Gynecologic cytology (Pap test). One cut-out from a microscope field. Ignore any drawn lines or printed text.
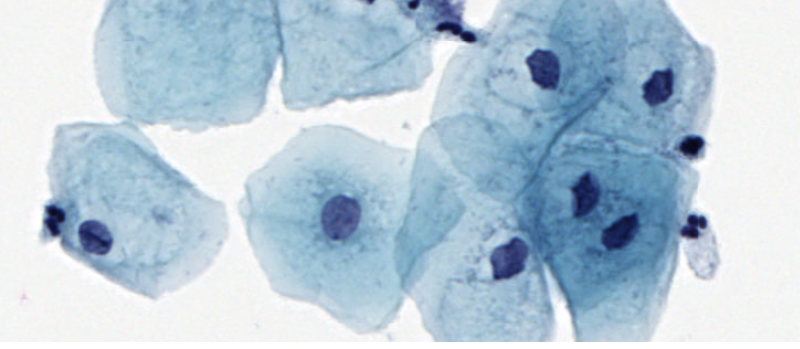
This shows intermediate squamous cell(s).